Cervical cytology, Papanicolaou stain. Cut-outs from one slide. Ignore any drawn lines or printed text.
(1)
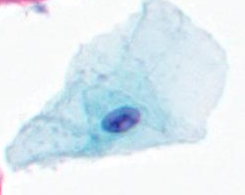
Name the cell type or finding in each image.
Intermediate squamous cell(s). Category: normal cellular component.
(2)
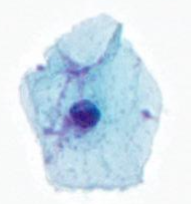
The finding here is intermediate squamous cell(s).
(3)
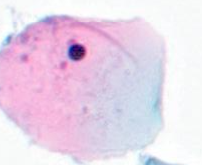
Interpretation: superficial squamous cell(s).